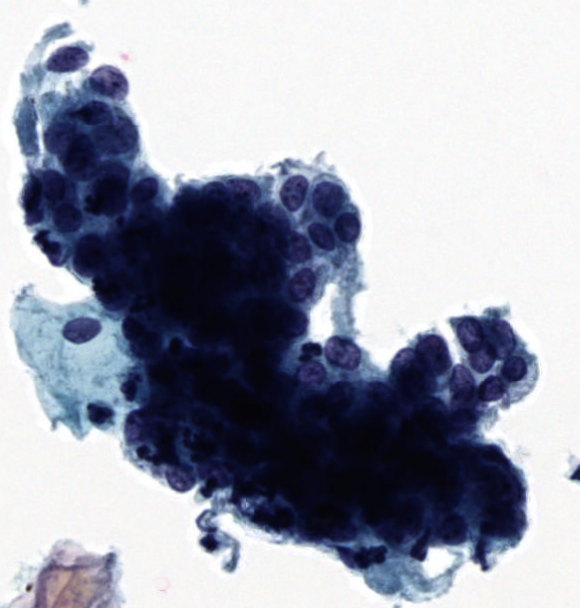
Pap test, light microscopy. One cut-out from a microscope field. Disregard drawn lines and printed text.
Seen here: atypical squamous cells, cannot exclude HSIL (ASC-H) (category: epithelial cell abnormality, squamous).